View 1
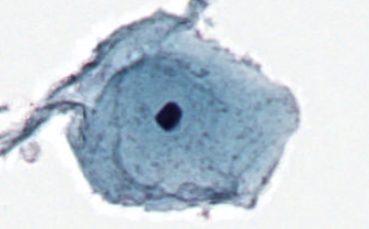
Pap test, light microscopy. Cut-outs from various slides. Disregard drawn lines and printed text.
Finding: superficial squamous cell(s)
Category: normal cellular component
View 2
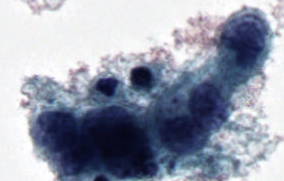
Finding: adenocarcinoma, NOS
Category: epithelial cell abnormality, glandular
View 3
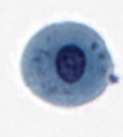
Finding: parabasal cell(s)
Category: normal cellular component
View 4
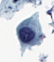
Finding: HSIL
Category: epithelial cell abnormality, squamous
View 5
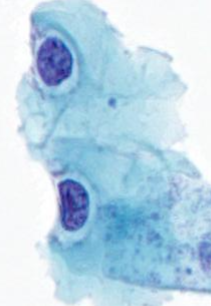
Finding: ASC-US
Category: epithelial cell abnormality, squamous
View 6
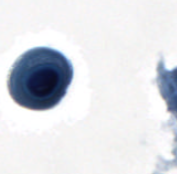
Finding: parabasal cell(s)
Category: normal cellular component